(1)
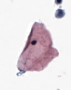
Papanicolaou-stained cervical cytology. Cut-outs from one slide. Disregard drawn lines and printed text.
The finding here is superficial squamous cell(s).
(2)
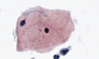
The finding here is superficial squamous cell(s).